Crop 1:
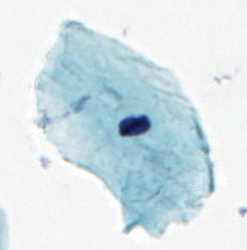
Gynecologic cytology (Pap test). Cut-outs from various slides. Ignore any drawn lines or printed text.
Finding: superficial squamous cell(s)
Category: normal cellular component
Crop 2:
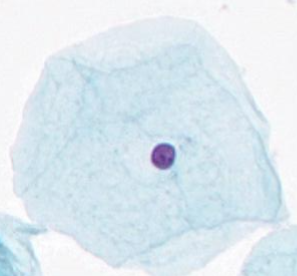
Finding: superficial squamous cell(s)
Category: normal cellular component
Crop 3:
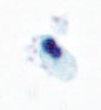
Finding: polymorphonuclear neutrophil(s)